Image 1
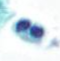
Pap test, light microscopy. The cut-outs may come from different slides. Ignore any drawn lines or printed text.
Interpretation: polymorphonuclear neutrophil(s).
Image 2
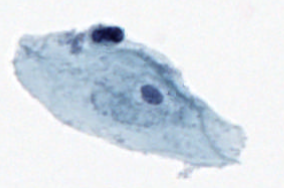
The finding here is intermediate squamous cell(s).
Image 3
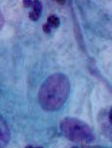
This shows intermediate squamous cell(s).
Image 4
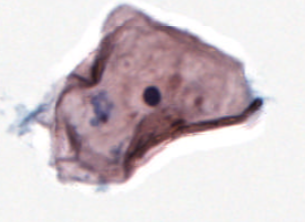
Superficial squamous cell(s).
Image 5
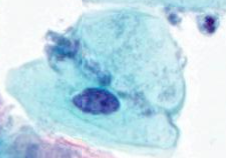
Interpretation: ASC-US.
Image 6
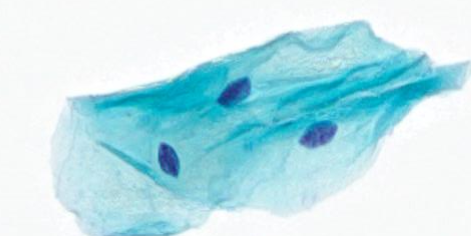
Seen here: intermediate squamous cell(s) (category: normal cellular component).